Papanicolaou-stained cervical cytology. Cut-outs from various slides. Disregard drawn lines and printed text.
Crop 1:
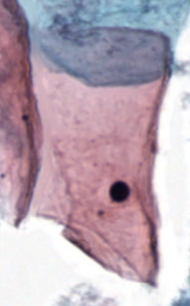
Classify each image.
The finding here is superficial squamous cell(s).
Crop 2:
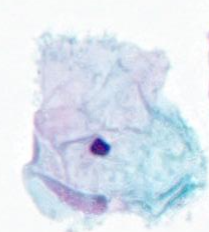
Superficial squamous cell(s). Category: normal cellular component.
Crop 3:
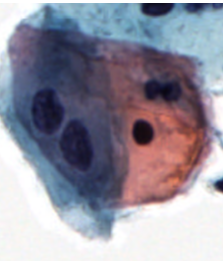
The finding here is ASC-US.
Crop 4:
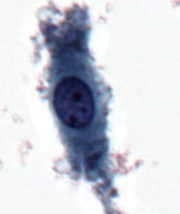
The finding here is squamous cell(s) with repair.
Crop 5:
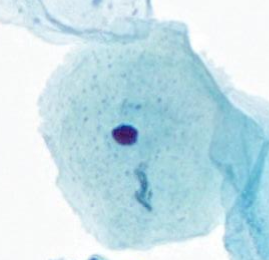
Interpretation: superficial squamous cell(s).